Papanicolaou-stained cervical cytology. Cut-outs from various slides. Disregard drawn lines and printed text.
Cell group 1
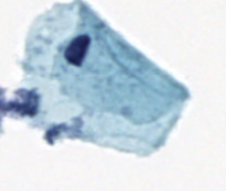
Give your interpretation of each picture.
Interpretation: superficial squamous cell(s).
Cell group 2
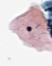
Seen here: superficial squamous cell(s) (category: normal cellular component).
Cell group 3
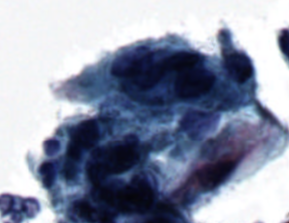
This shows endocervical glandular cell(s).